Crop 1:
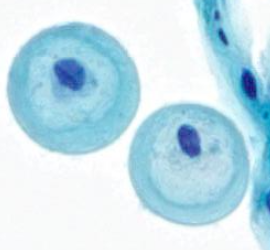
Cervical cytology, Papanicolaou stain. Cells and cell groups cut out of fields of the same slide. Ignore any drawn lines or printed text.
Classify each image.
This shows intermediate squamous cell(s).
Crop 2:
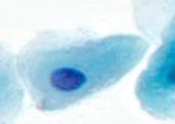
Seen here: squamous metaplasia (category: non-neoplastic finding).
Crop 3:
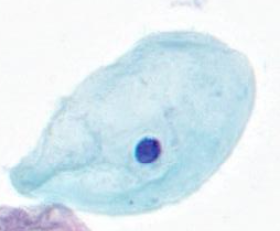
The finding here is intermediate squamous cell(s).
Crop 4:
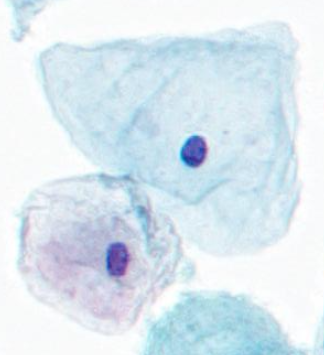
This shows intermediate squamous cell(s).
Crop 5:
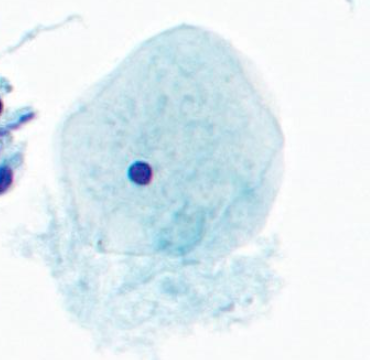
Superficial squamous cell(s). Category: normal cellular component.